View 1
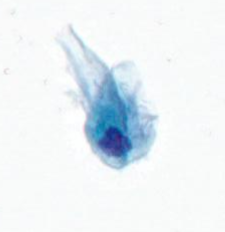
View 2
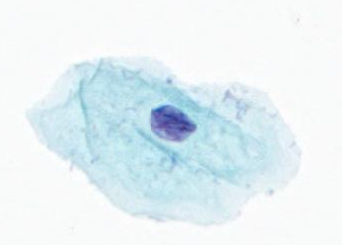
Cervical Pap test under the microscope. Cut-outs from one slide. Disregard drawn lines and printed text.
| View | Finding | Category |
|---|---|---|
| 1 | squamous metaplasia | non-neoplastic finding |
| 2 | intermediate squamous cell(s) | normal cellular component |